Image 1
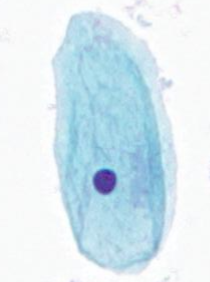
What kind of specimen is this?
Papanicolaou-stained cervical cytology.
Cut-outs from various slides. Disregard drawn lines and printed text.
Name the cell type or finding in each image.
Superficial squamous cell(s).
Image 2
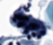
Endocervical glandular cell(s).
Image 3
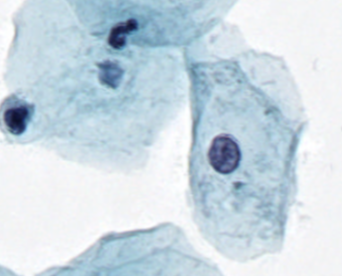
Intermediate squamous cell(s). Category: normal cellular component.
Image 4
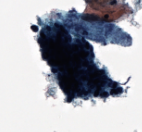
Interpretation: atypical glandular cells, NOS.
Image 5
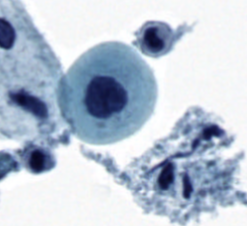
Squamous metaplasia. Category: non-neoplastic finding.
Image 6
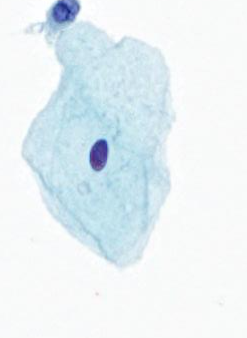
This shows superficial squamous cell(s).
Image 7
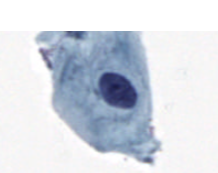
Seen here: intermediate squamous cell(s) (category: normal cellular component).
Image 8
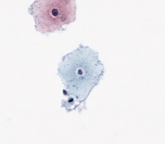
The finding here is squamous cell(s) with a perinuclear halo.